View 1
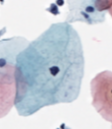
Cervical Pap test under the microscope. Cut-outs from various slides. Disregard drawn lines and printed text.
{"finding": "intermediate squamous cell(s)", "category": "normal cellular component"}
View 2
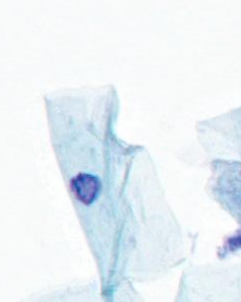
{"finding": "ASC-US", "category": "epithelial cell abnormality, squamous"}
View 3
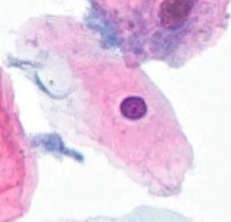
{"finding": "squamous cell(s) with repair", "category": "non-neoplastic finding"}
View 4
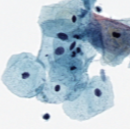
{"finding": "intermediate squamous cell(s)", "category": "normal cellular component"}